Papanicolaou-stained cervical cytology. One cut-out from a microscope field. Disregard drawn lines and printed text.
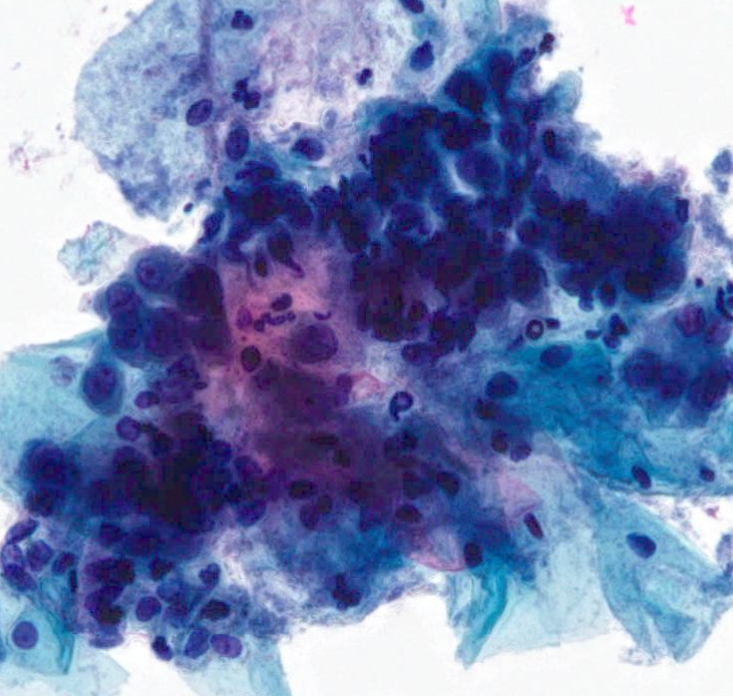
Squamous metaplasia. Category: non-neoplastic finding.